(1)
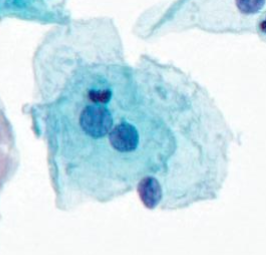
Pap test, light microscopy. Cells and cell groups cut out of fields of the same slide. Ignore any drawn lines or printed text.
Finding: intermediate squamous cell(s)
Category: normal cellular component
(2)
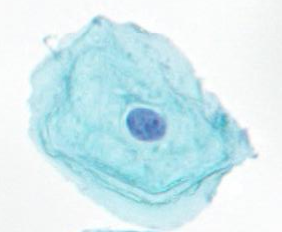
Finding: intermediate squamous cell(s)
Category: normal cellular component
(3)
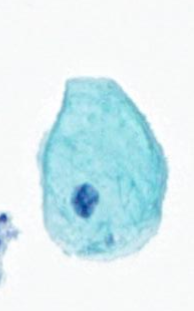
Finding: intermediate squamous cell(s)
Category: normal cellular component
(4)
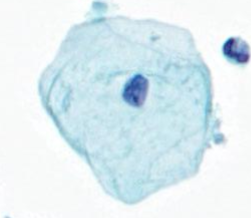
Finding: intermediate squamous cell(s)
Category: normal cellular component
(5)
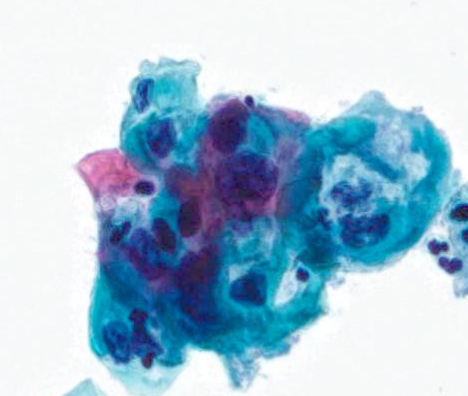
Finding: LSIL
Category: epithelial cell abnormality, squamous
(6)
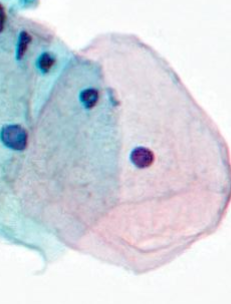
Finding: superficial squamous cell(s)
Category: normal cellular component